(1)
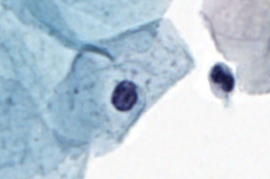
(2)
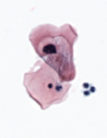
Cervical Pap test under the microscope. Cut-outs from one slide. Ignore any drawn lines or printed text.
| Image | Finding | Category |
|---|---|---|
| 1 | intermediate squamous cell(s) | normal cellular component |
| 2 | LSIL | epithelial cell abnormality, squamous |